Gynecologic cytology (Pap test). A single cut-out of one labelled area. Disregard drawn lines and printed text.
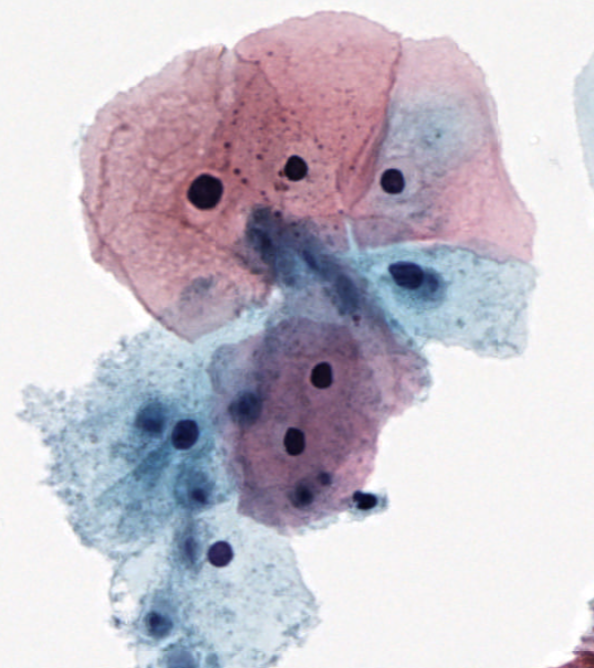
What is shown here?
The finding here is Gardnerella vaginalis.